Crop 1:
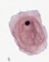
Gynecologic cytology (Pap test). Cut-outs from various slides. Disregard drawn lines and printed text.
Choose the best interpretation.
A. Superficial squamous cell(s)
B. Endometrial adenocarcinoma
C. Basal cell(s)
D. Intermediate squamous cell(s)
A. Superficial squamous cell(s)
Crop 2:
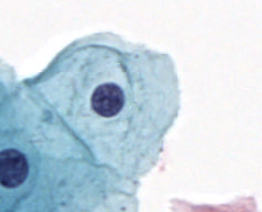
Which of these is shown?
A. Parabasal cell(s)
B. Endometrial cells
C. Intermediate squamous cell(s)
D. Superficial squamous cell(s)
C. Intermediate squamous cell(s)
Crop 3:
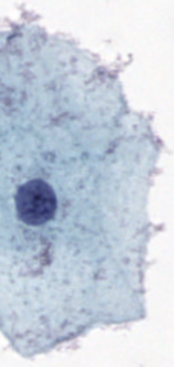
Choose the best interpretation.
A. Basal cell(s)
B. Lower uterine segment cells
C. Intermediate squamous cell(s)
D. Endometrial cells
C. Intermediate squamous cell(s)